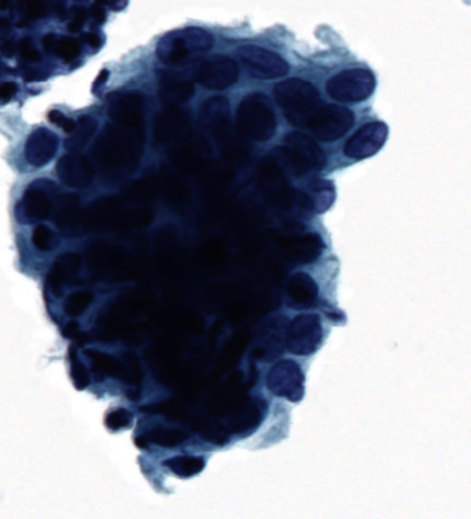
Cervical Pap test under the microscope.
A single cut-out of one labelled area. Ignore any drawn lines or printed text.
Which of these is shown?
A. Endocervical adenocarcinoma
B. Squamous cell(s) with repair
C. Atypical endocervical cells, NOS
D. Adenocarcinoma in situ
A. Endocervical adenocarcinoma